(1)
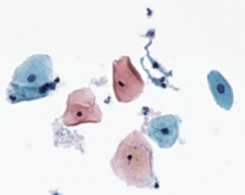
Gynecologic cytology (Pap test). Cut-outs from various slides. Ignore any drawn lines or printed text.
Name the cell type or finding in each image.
Read as superficial squamous cell(s).
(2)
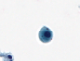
Read as parabasal cell(s).
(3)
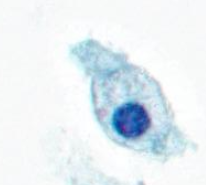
Interpretation: atypical squamous cells of undetermined significance (ASC-US).